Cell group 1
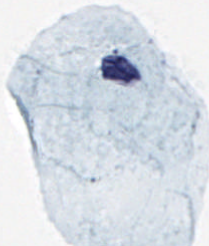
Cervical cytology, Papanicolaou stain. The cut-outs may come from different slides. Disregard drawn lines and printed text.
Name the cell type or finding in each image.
Read as intermediate squamous cell(s).
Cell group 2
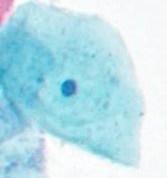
Interpretation: superficial squamous cell(s).
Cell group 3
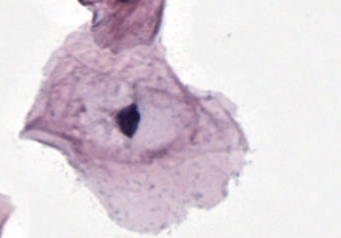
Interpretation: superficial squamous cell(s).
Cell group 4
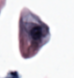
Interpretation: ASC-US.
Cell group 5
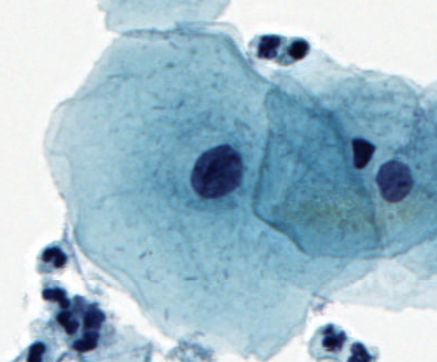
This shows intermediate squamous cell(s).